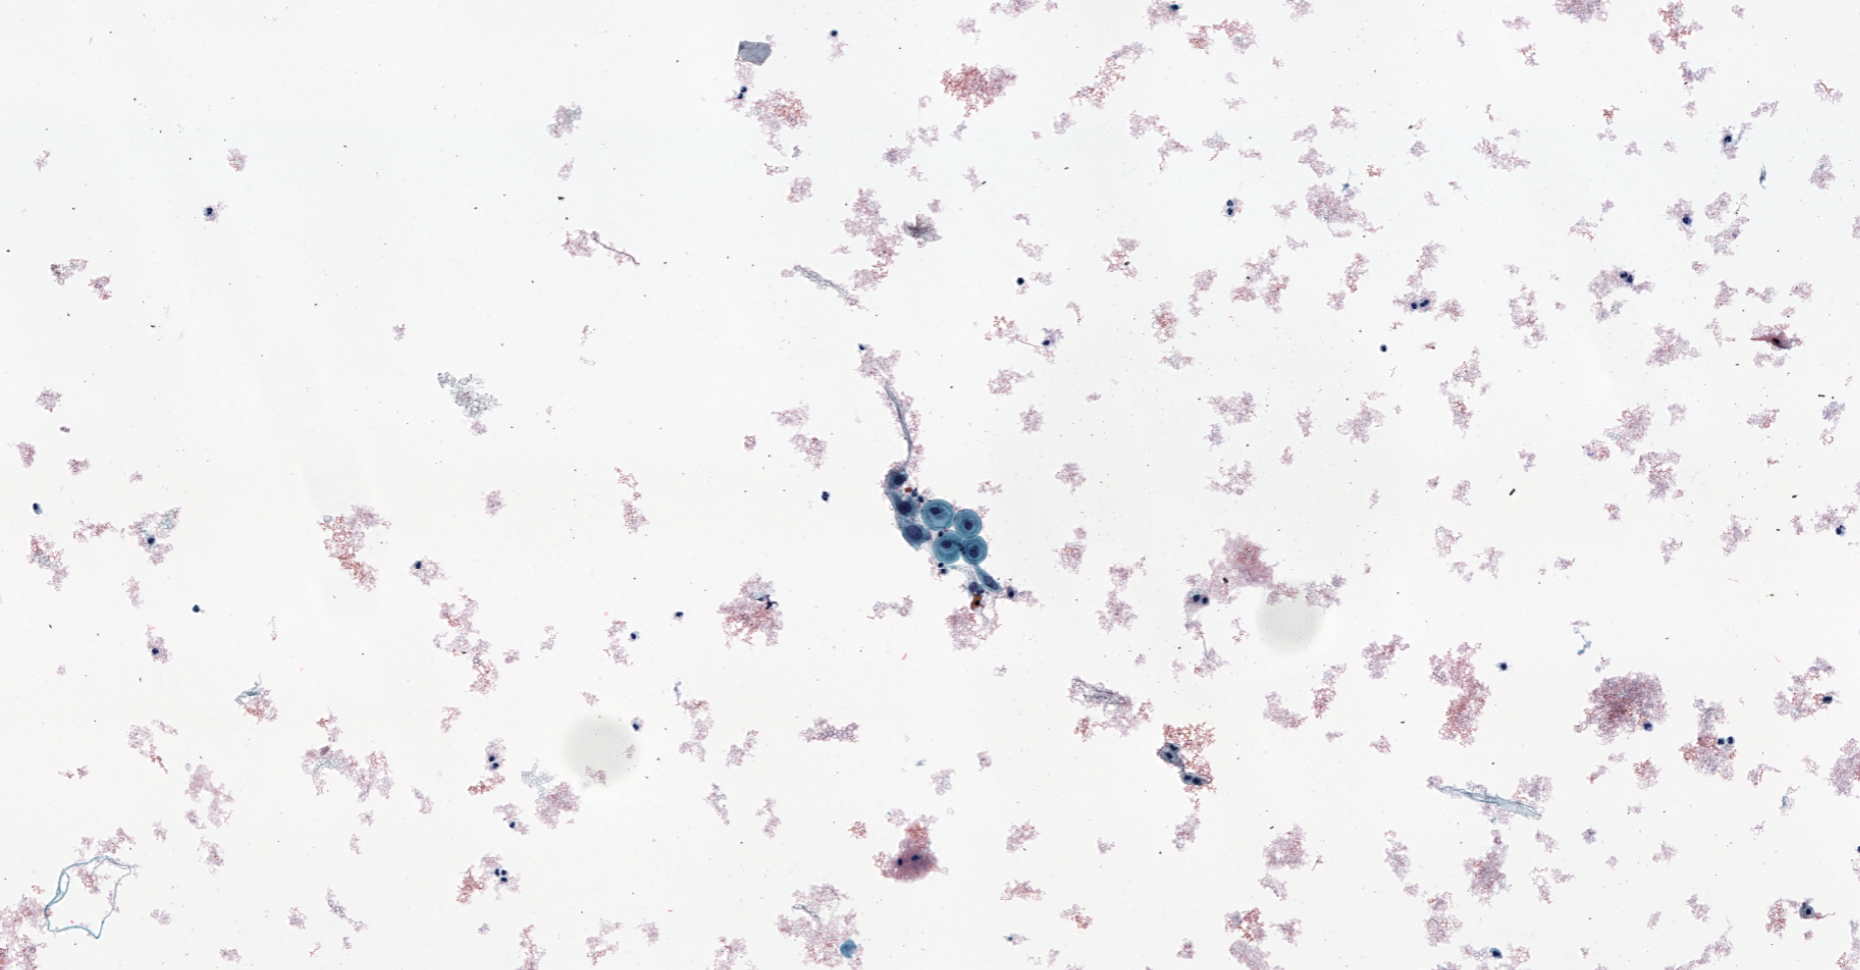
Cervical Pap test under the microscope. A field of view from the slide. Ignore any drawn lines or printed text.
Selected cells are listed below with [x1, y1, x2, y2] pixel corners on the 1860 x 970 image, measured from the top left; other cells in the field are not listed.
- [805, 445, 1109, 688]: high-grade squamous intraepithelial lesion (HSIL)
- [992, 255, 1052, 311]: neutrophil(s)
- [1484, 637, 1526, 698]: neutrophil(s)